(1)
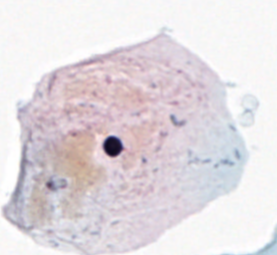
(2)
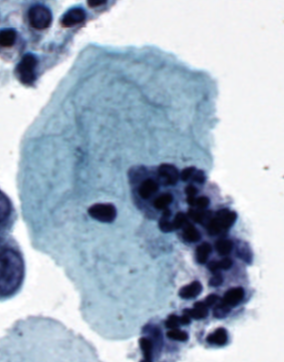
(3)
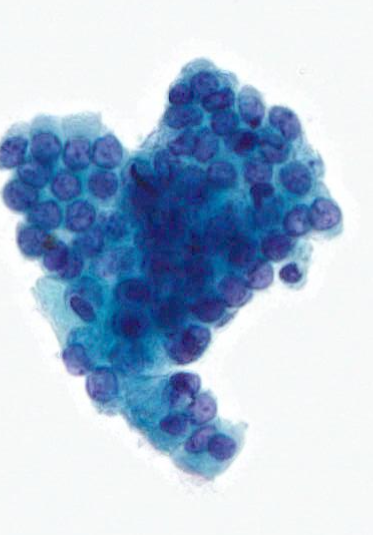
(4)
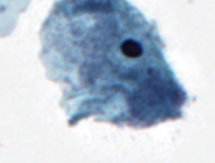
Cervical Pap test under the microscope.
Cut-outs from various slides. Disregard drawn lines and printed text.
Image 1: superficial squamous cell(s)
Image 2: superficial squamous cell(s)
Image 3: endometrial cells
Image 4: Gardnerella vaginalis (shift in flora suggestive of bacterial vaginosis)